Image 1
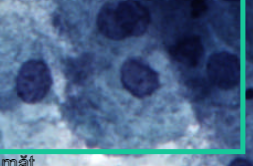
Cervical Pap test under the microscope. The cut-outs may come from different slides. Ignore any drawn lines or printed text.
Read as intermediate squamous cell(s).
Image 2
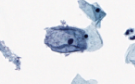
This shows Gardnerella vaginalis.
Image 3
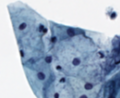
This shows Gardnerella vaginalis.
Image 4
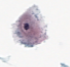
This shows superficial squamous cell(s).
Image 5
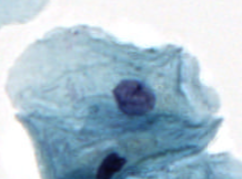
This shows intermediate squamous cell(s).